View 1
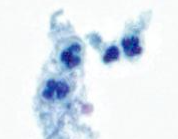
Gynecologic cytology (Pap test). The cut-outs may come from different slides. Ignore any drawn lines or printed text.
Finding: polymorphonuclear neutrophil(s)
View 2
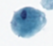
Finding: squamous metaplasia
Category: non-neoplastic finding
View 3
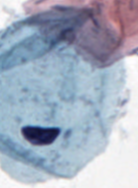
Finding: intermediate squamous cell(s)
Category: normal cellular component
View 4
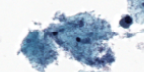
Finding: shift in flora suggestive of bacterial vaginosis
Category: organism
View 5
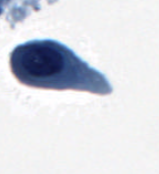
Finding: squamous metaplasia
Category: non-neoplastic finding
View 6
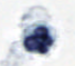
Finding: polymorphonuclear neutrophil(s)
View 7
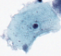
Finding: superficial squamous cell(s)
Category: normal cellular component
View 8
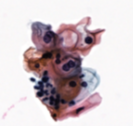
Finding: LSIL
Category: epithelial cell abnormality, squamous